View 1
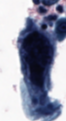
Cervical cytology, Papanicolaou stain.
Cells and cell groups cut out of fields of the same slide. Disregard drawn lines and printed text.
Interpretation: cellular changes consistent with herpes simplex virus.
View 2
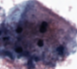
Seen here: shift in flora suggestive of bacterial vaginosis (category: organism).
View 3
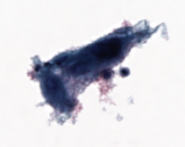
This shows cellular changes consistent with herpes simplex virus.
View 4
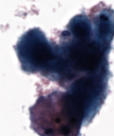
This shows shift in flora suggestive of bacterial vaginosis.
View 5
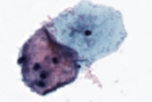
This shows shift in flora suggestive of bacterial vaginosis.
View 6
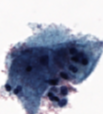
The finding here is shift in flora suggestive of bacterial vaginosis.